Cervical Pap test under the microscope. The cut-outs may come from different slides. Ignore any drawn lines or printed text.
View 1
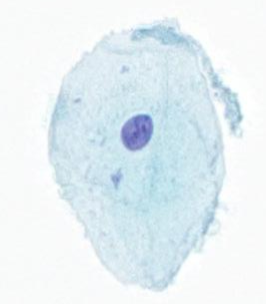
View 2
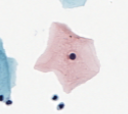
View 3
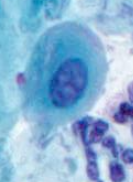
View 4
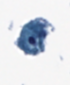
{"view_1": "intermediate squamous cell(s)", "view_2": "superficial squamous cell(s)", "view_3": "squamous metaplasia", "view_4": "Gardnerella vaginalis"}